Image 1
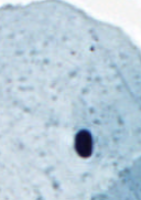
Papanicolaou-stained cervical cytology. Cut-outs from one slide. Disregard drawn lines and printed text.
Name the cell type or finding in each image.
Seen here: superficial squamous cell(s) (category: normal cellular component).
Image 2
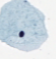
Seen here: superficial squamous cell(s) (category: normal cellular component).
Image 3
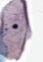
The finding here is superficial squamous cell(s).
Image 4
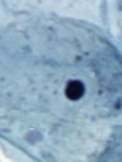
This shows superficial squamous cell(s).